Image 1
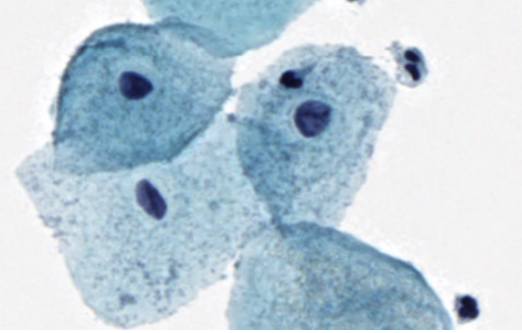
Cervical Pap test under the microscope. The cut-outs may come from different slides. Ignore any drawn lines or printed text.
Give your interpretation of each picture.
Interpretation: intermediate squamous cell(s).
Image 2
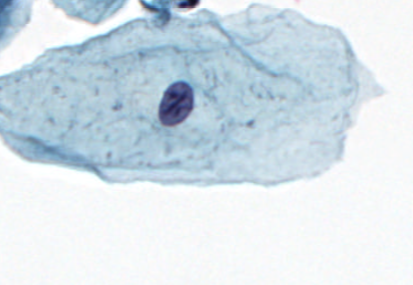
This shows intermediate squamous cell(s).
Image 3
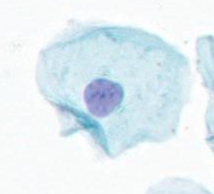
Interpretation: intermediate squamous cell(s).
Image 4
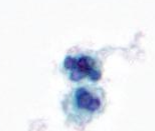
The finding here is polymorphonuclear neutrophil(s).
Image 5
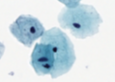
Interpretation: superficial squamous cell(s).
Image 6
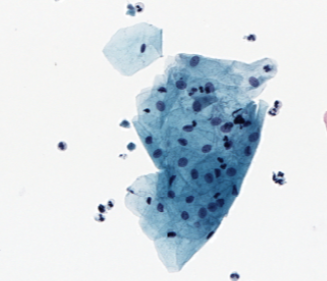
Intermediate squamous cell(s). Category: normal cellular component.
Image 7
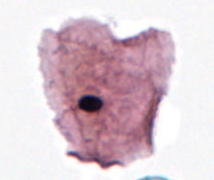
The finding here is superficial squamous cell(s).
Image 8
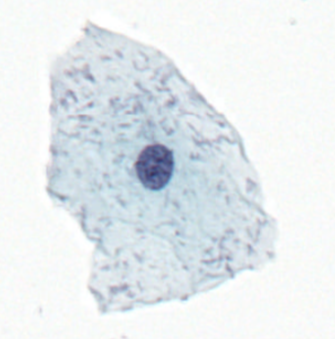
Interpretation: intermediate squamous cell(s).